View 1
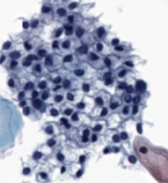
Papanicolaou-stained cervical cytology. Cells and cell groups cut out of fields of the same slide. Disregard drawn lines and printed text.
Endocervical glandular cell(s).
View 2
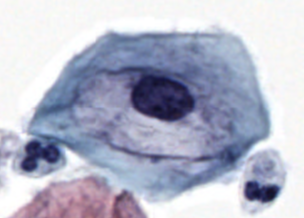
LSIL. Category: epithelial cell abnormality, squamous.
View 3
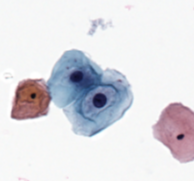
LSIL. Category: epithelial cell abnormality, squamous.
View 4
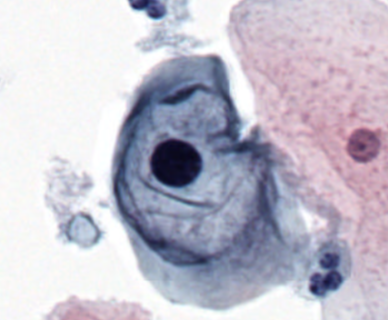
The finding here is ASC-US.
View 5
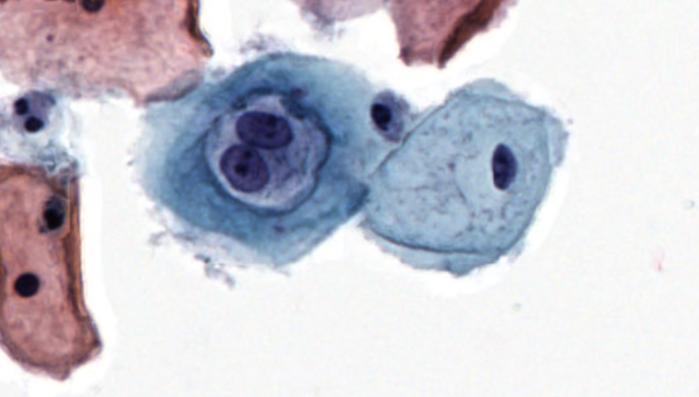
Seen here: LSIL (category: epithelial cell abnormality, squamous).
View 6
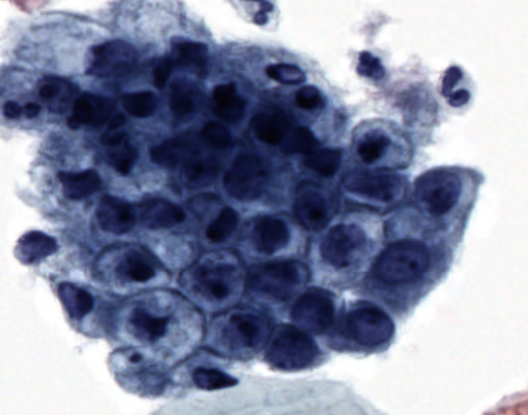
Endocervical glandular cell(s). Category: normal cellular component.